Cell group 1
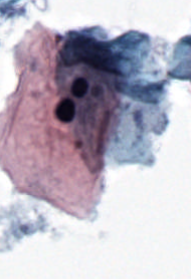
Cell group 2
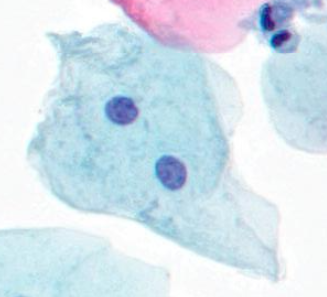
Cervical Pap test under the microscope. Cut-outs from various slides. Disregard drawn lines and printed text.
Cell group 1: superficial squamous cell(s)
Cell group 2: intermediate squamous cell(s)